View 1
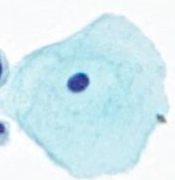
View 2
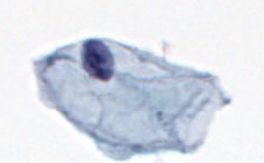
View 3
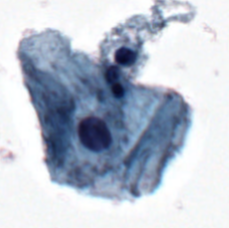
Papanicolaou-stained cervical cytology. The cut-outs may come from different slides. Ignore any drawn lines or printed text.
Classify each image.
View 1: superficial squamous cell(s)
View 2: intermediate squamous cell(s)
View 3: intermediate squamous cell(s)